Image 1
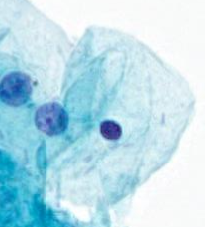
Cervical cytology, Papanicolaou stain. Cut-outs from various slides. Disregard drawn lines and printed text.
Finding: superficial squamous cell(s)
Category: normal cellular component
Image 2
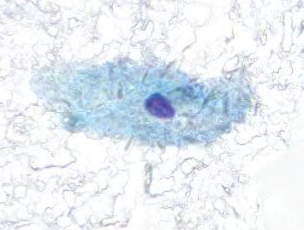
Finding: superficial squamous cell(s)
Category: normal cellular component